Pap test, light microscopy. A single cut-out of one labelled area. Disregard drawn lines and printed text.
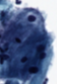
{"finding": "Gardnerella vaginalis", "category": "organism"}